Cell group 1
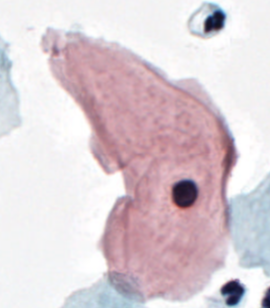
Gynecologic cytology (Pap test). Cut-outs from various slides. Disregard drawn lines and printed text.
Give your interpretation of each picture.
Interpretation: superficial squamous cell(s).
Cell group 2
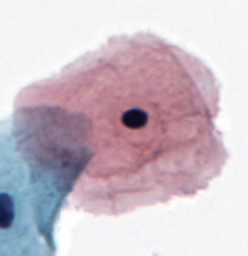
Seen here: superficial squamous cell(s) (category: normal cellular component).
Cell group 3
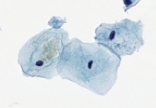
This shows superficial squamous cell(s).
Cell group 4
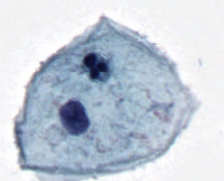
Intermediate squamous cell(s).
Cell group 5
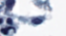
Seen here: endocervical cell(s) (category: normal cellular component).
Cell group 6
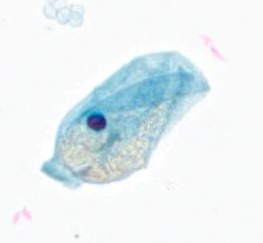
The finding here is superficial squamous cell(s).